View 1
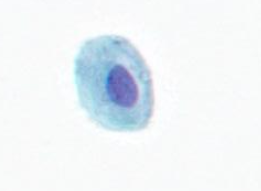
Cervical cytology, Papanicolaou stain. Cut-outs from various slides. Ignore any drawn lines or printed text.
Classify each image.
Seen here: squamous metaplasia (category: non-neoplastic finding).
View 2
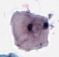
Read as superficial squamous cell(s).
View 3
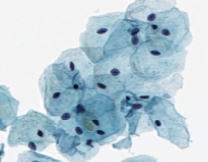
The finding here is intermediate squamous cell(s).
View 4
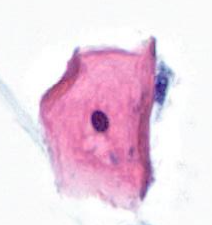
Superficial squamous cell(s). Category: normal cellular component.